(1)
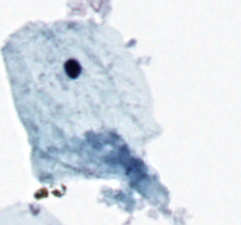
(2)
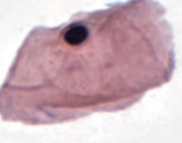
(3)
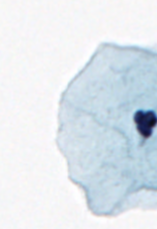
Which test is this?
Cervical Pap test under the microscope.
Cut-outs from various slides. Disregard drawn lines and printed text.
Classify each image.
Image 1: superficial squamous cell(s)
Image 2: superficial squamous cell(s)
Image 3: intermediate squamous cell(s)